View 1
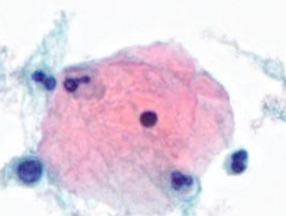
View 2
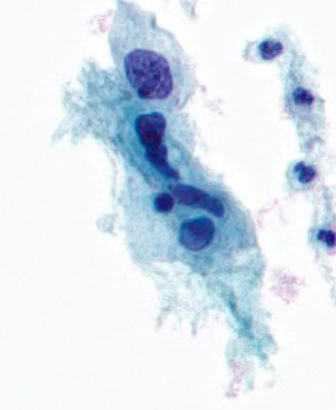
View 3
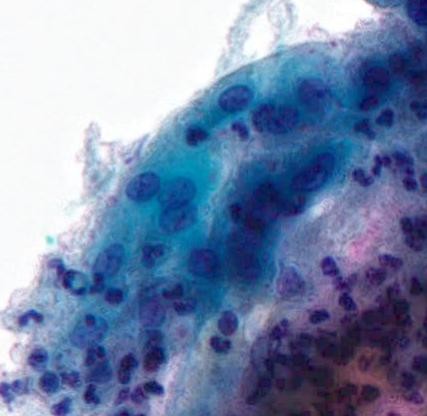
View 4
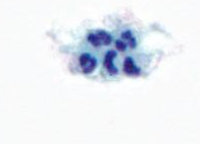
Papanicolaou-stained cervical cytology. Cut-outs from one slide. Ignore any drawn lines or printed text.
View 1: superficial squamous cell(s)
View 2: HSIL
View 3: squamous metaplasia
View 4: polymorphonuclear neutrophil(s)